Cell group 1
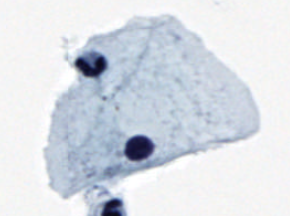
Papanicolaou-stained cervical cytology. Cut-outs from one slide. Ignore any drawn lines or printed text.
The finding here is superficial squamous cell(s).
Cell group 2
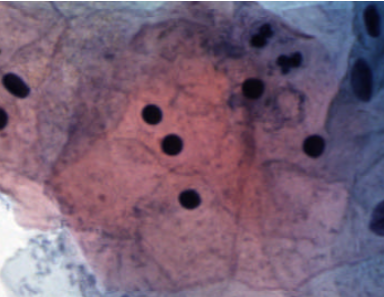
Superficial squamous cell(s).
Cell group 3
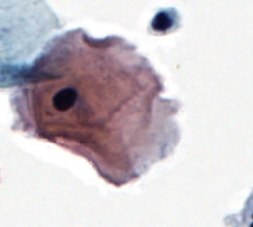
Superficial squamous cell(s).
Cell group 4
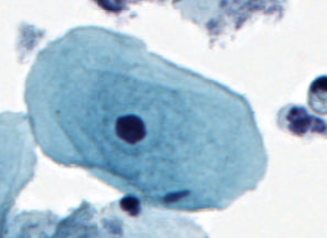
Intermediate squamous cell(s).
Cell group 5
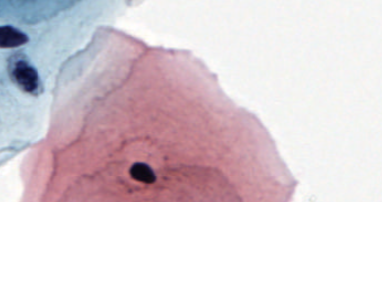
Superficial squamous cell(s). Category: normal cellular component.